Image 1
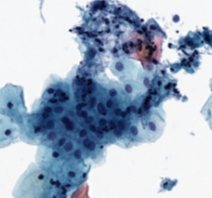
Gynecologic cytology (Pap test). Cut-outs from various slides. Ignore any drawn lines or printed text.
Seen here: squamous cell(s) with repair (category: non-neoplastic finding).
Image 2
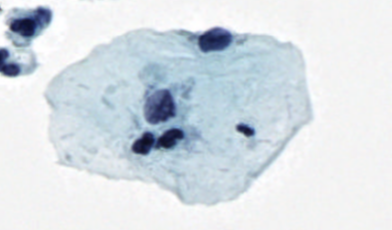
Interpretation: intermediate squamous cell(s).
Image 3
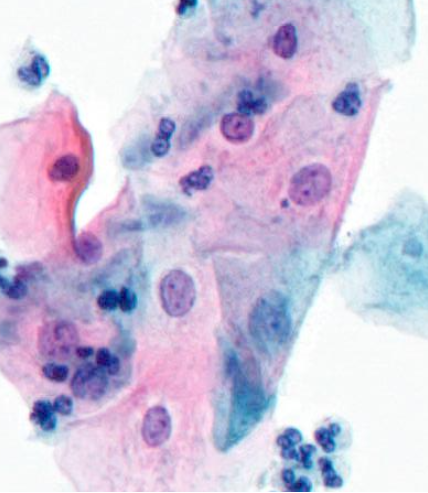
Seen here: intermediate squamous cell(s) (category: normal cellular component).
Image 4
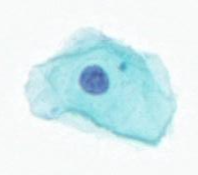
Read as intermediate squamous cell(s).
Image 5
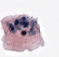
The finding here is superficial squamous cell(s).
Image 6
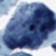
The finding here is shift in flora suggestive of bacterial vaginosis.